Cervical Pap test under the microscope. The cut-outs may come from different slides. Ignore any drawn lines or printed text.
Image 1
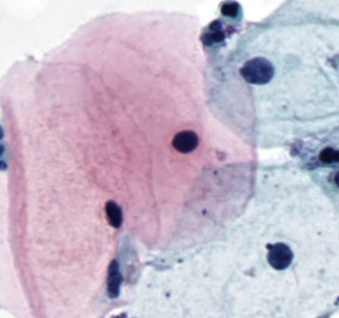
Superficial squamous cell(s).
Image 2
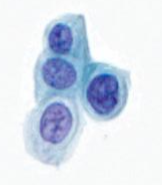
Interpretation: HSIL.
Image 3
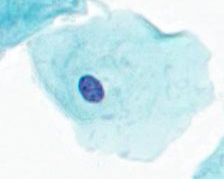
Intermediate squamous cell(s).
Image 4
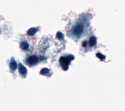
Atypical squamous cells, cannot exclude HSIL (ASC-H). Category: epithelial cell abnormality, squamous.
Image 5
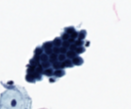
Seen here: endocervical cell(s) (category: normal cellular component).
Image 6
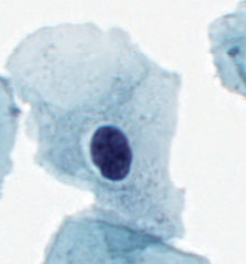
The finding here is intermediate squamous cell(s).
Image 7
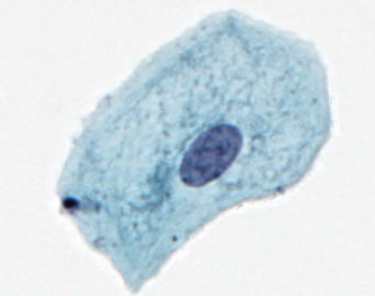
Read as intermediate squamous cell(s).
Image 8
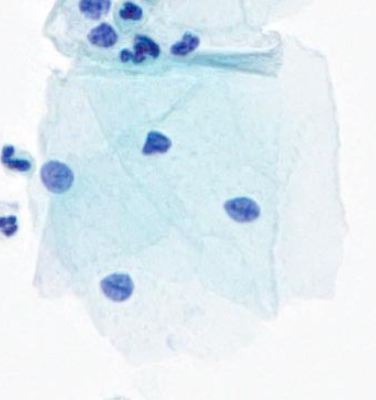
Seen here: intermediate squamous cell(s) (category: normal cellular component).